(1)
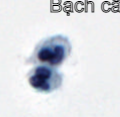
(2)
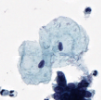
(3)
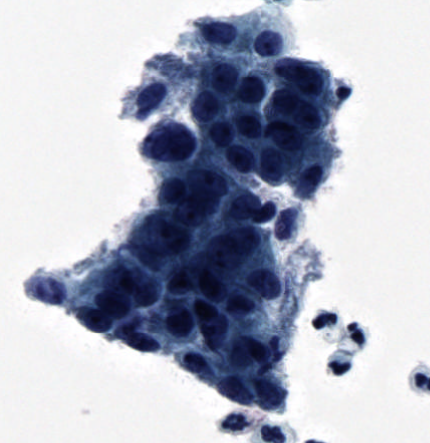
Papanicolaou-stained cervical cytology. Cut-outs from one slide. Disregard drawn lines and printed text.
Image 1: polymorphonuclear neutrophil(s)
Image 2: intermediate squamous cell(s)
Image 3: atypical endocervical cells, favor neoplastic